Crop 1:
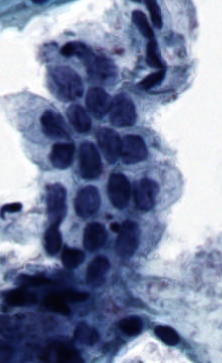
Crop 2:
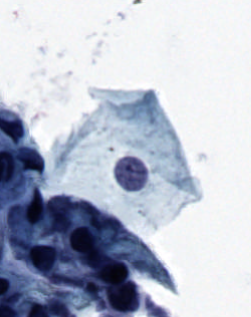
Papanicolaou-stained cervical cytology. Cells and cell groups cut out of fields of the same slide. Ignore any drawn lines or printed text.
{"crop_1": "endocervical cell(s)", "crop_2": "intermediate squamous cell(s)"}